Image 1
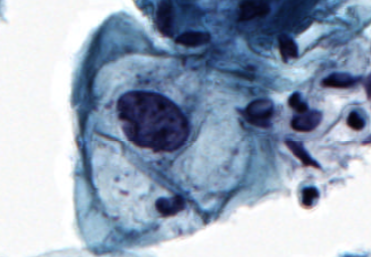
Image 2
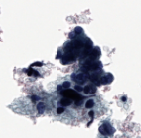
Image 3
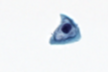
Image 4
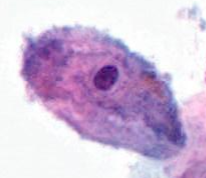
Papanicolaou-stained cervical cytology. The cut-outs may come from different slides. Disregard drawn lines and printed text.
{"image_1": "LSIL", "image_2": "HSIL", "image_3": "LSIL", "image_4": "Gardnerella vaginalis"}